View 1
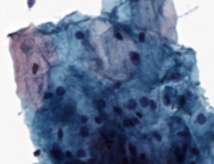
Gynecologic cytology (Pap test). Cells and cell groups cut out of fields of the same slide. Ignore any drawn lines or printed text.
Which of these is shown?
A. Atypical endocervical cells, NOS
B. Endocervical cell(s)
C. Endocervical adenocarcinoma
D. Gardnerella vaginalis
D. Gardnerella vaginalis
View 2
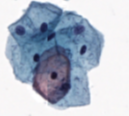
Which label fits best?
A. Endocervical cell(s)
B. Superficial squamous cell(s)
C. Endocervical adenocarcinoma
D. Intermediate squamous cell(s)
B. Superficial squamous cell(s)
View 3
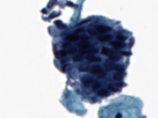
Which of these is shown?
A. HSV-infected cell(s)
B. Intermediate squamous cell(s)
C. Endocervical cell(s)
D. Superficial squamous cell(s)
C. Endocervical cell(s)